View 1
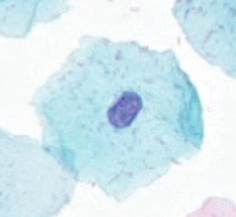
Cervical cytology, Papanicolaou stain.
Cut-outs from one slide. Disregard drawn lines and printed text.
Finding: intermediate squamous cell(s)
Category: normal cellular component
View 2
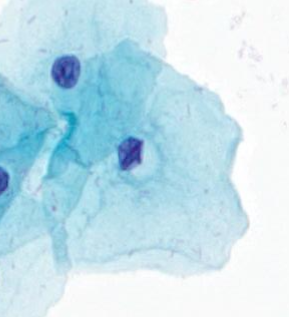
Finding: intermediate squamous cell(s)
Category: normal cellular component
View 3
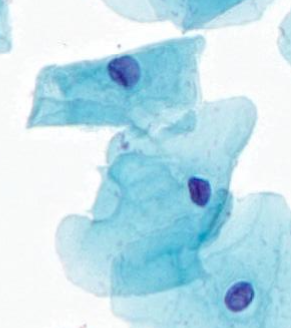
Finding: intermediate squamous cell(s)
Category: normal cellular component
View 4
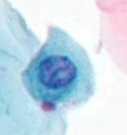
Finding: squamous metaplasia
Category: non-neoplastic finding
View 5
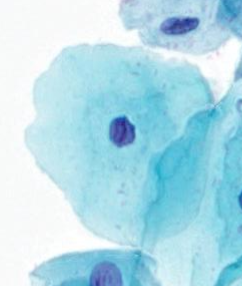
Finding: intermediate squamous cell(s)
Category: normal cellular component
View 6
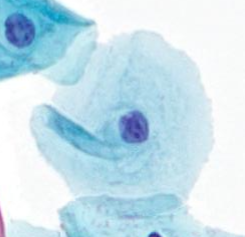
Finding: intermediate squamous cell(s)
Category: normal cellular component
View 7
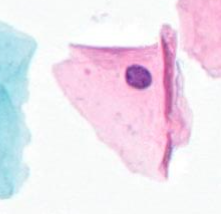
Finding: superficial squamous cell(s)
Category: normal cellular component
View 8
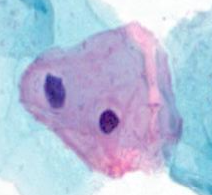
Finding: superficial squamous cell(s)
Category: normal cellular component